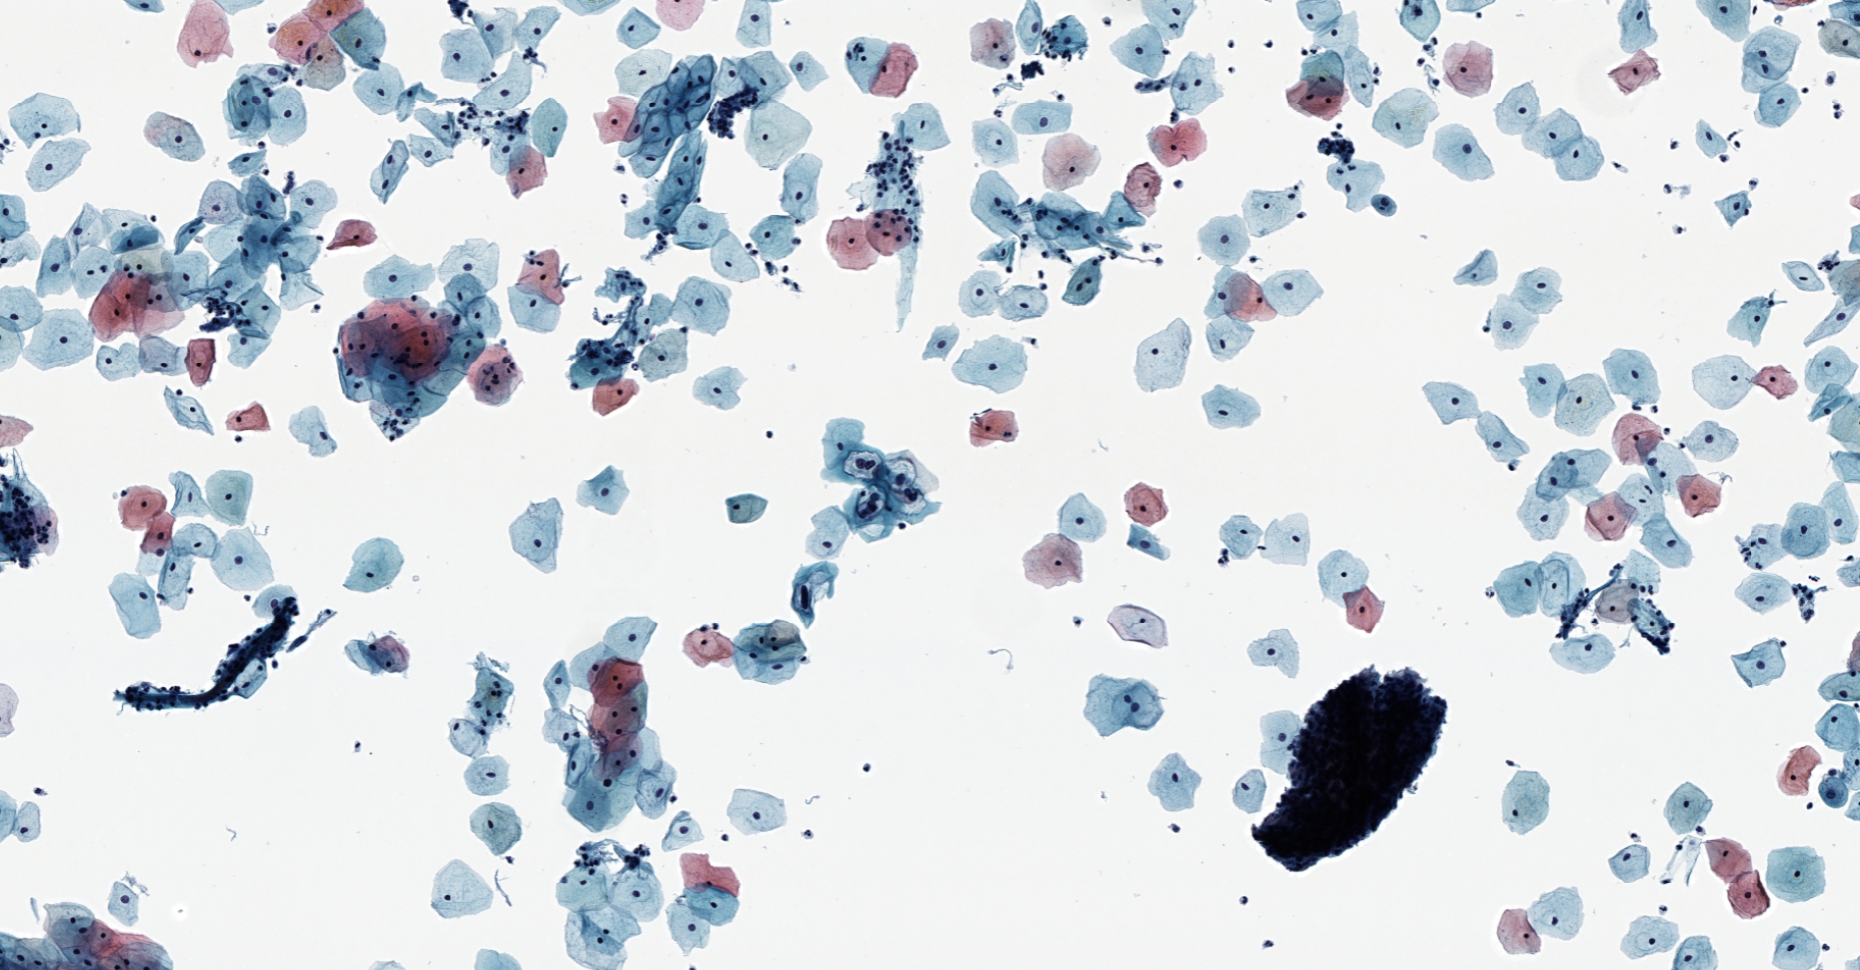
Pap test, light microscopy.
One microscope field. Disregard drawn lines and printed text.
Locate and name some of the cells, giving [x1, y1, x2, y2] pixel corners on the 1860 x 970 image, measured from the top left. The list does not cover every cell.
LSIL at [791, 423, 962, 557]
Intermediate squamous cell(s) at [928, 290, 1056, 412]
Intermediate squamous cell(s) at [1215, 497, 1342, 612]
Intermediate squamous cell(s) at [1469, 75, 1615, 204]